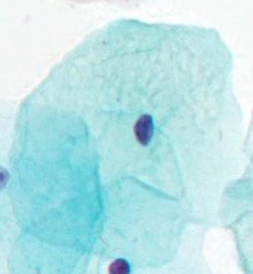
Cervical cytology, Papanicolaou stain.
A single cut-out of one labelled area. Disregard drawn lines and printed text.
Interpretation: superficial squamous cell(s).